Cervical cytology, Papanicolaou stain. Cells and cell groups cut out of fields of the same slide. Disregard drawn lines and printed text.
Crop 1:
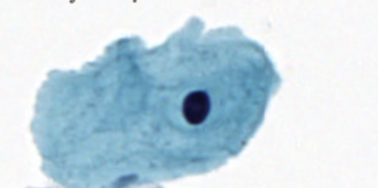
{"finding": "superficial squamous cell(s)", "category": "normal cellular component"}
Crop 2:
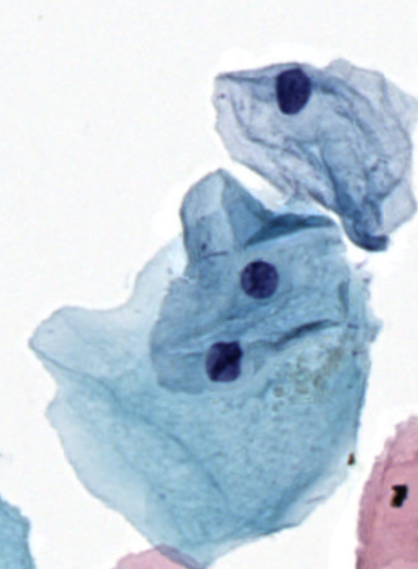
{"finding": "intermediate squamous cell(s)", "category": "normal cellular component"}
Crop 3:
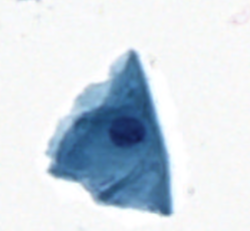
{"finding": "intermediate squamous cell(s)", "category": "normal cellular component"}
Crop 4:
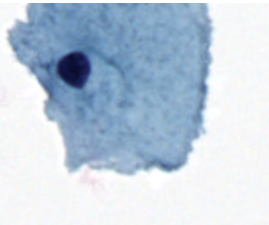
{"finding": "intermediate squamous cell(s)", "category": "normal cellular component"}
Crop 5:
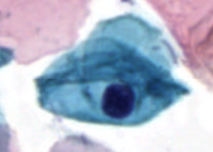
{"finding": "intermediate squamous cell(s)", "category": "normal cellular component"}
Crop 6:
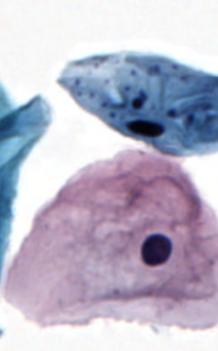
{"finding": "superficial squamous cell(s)", "category": "normal cellular component"}